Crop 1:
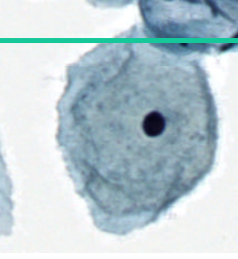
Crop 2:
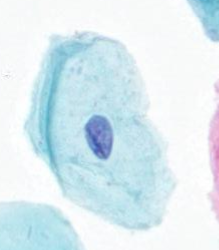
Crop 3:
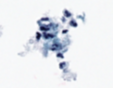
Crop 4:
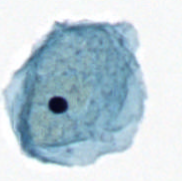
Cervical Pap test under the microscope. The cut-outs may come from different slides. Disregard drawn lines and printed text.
Crop 1: intermediate squamous cell(s)
Crop 2: intermediate squamous cell(s)
Crop 3: neutrophil(s)
Crop 4: superficial squamous cell(s)